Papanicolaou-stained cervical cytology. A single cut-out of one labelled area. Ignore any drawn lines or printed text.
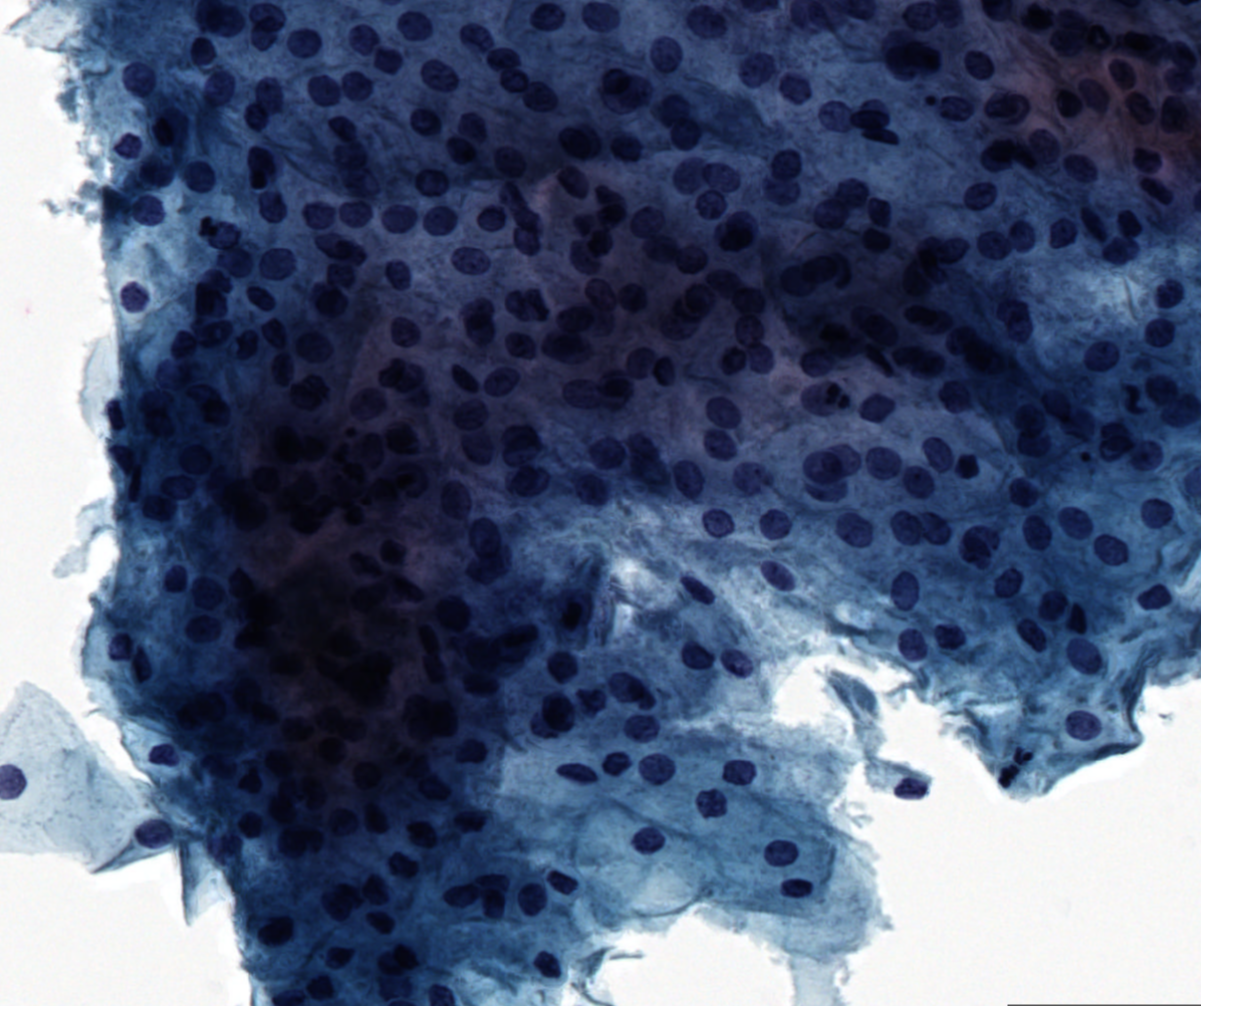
Atypical squamous cells of undetermined significance (ASC-US).